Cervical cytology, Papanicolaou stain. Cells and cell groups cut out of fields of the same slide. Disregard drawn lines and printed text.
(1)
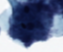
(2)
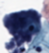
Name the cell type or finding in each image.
Image 1: shift in flora suggestive of bacterial vaginosis
Image 2: shift in flora suggestive of bacterial vaginosis